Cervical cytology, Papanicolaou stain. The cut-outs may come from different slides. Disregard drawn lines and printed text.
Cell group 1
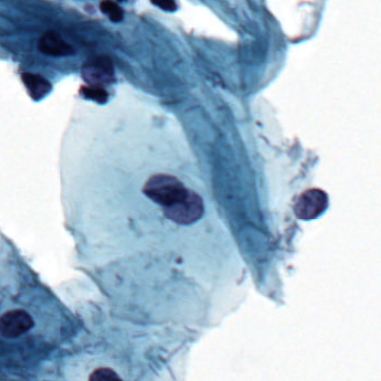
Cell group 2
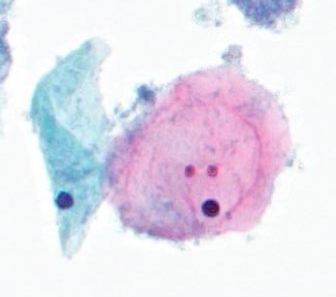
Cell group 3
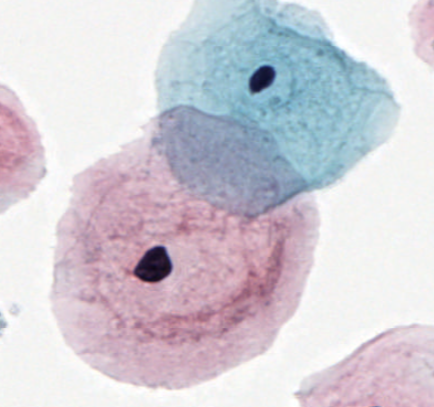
{"cell_group_1": "intermediate squamous cell(s)", "cell_group_2": "superficial squamous cell(s)", "cell_group_3": "superficial squamous cell(s)"}